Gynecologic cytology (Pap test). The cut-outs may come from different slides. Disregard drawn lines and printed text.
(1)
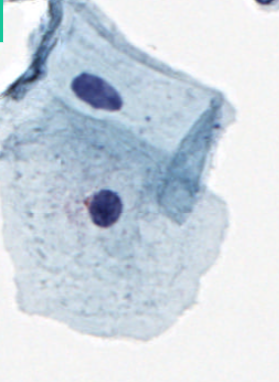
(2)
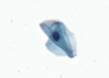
{"image_1": "intermediate squamous cell(s)", "image_2": "intermediate squamous cell(s)"}